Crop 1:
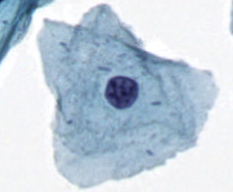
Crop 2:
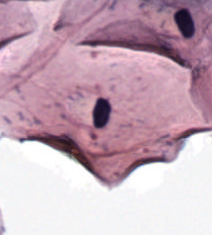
Pap test, light microscopy.
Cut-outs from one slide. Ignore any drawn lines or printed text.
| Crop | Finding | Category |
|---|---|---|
| 1 | intermediate squamous cell(s) | normal cellular component |
| 2 | superficial squamous cell(s) | normal cellular component |